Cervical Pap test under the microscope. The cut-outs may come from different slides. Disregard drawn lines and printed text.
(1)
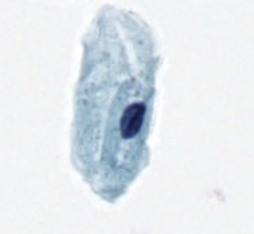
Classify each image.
Intermediate squamous cell(s). Category: normal cellular component.
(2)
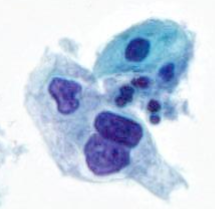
HSIL.
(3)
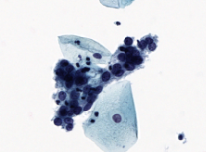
HSIL.
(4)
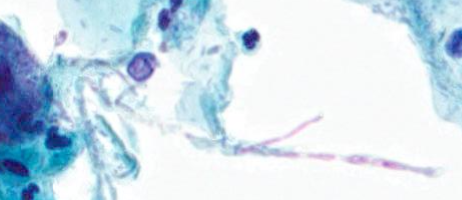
Fungal organisms morphologically consistent with Candida spp. Category: organism.
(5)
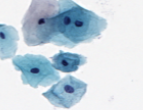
Read as intermediate squamous cell(s).
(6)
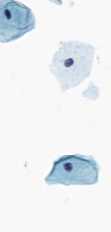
Intermediate squamous cell(s).
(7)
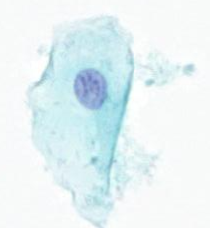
Seen here: intermediate squamous cell(s) (category: normal cellular component).
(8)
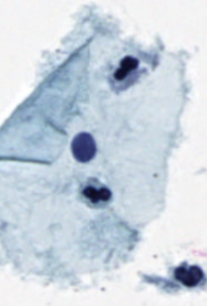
Read as superficial squamous cell(s).